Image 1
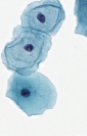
Papanicolaou-stained cervical cytology.
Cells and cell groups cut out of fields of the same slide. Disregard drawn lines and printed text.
Intermediate squamous cell(s).
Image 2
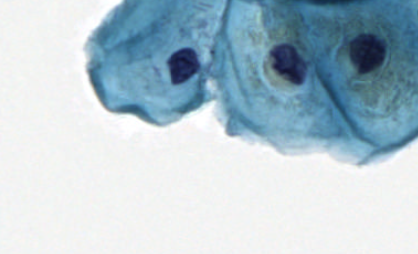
Seen here: intermediate squamous cell(s) (category: normal cellular component).
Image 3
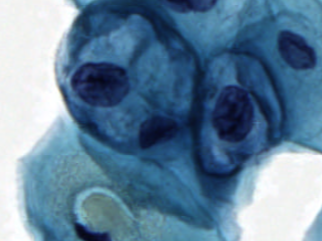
Seen here: low-grade squamous intraepithelial lesion (LSIL) (category: epithelial cell abnormality, squamous).
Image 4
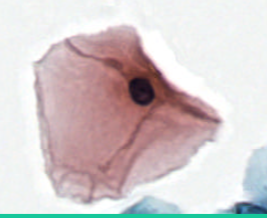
Read as superficial squamous cell(s).
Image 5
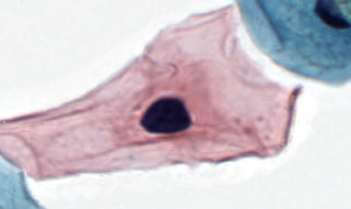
This shows atypical squamous cells of undetermined significance (ASC-US).
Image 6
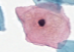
Superficial squamous cell(s).